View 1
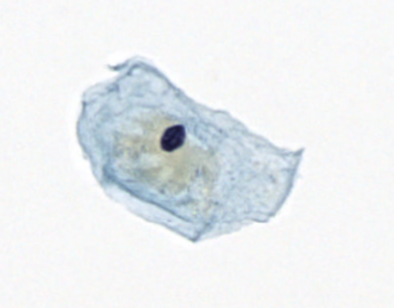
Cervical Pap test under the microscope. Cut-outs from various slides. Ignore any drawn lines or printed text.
The finding here is superficial squamous cell(s).
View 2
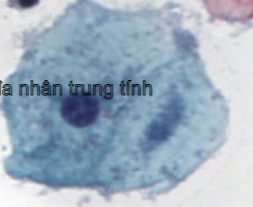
Intermediate squamous cell(s).
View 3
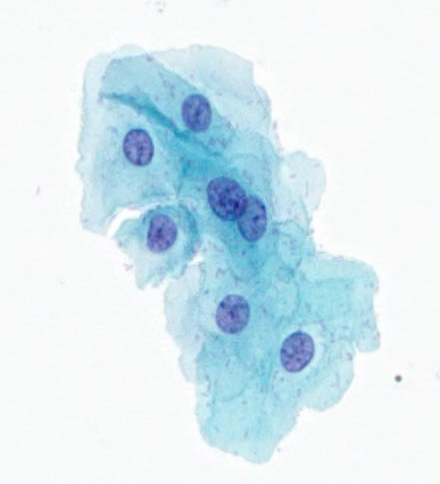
Read as intermediate squamous cell(s).
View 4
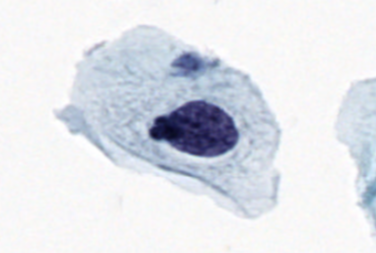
Interpretation: ASC-H.